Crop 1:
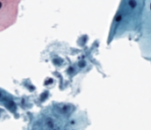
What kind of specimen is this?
Gynecologic cytology (Pap test).
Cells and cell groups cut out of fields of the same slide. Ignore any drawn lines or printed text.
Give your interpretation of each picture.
Read as Trichomonas vaginalis.
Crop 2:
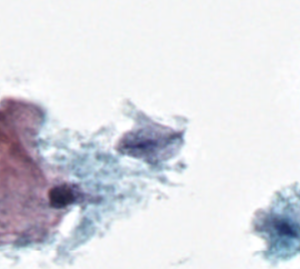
Trichomonas vaginalis.
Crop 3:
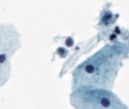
Trichomonas vaginalis.
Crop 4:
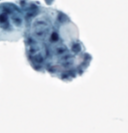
Read as Trichomonas vaginalis.
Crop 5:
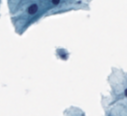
Interpretation: Trichomonas vaginalis.